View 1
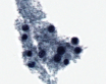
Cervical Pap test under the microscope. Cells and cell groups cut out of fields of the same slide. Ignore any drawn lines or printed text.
This shows neutrophil(s).
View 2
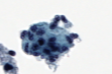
Neutrophil(s).
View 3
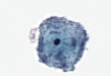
Gardnerella vaginalis (shift in flora suggestive of bacterial vaginosis). Category: organism.
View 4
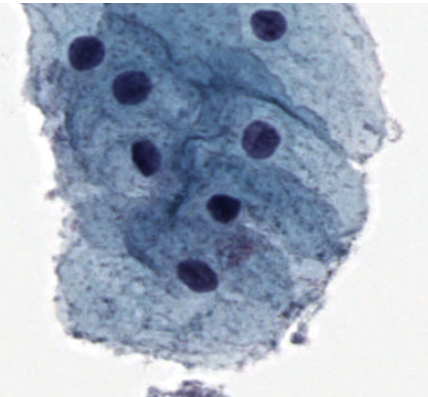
Read as intermediate squamous cell(s).